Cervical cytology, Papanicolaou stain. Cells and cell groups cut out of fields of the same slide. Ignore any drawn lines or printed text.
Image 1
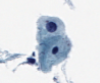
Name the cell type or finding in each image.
Seen here: low-grade squamous intraepithelial lesion (LSIL) (category: epithelial cell abnormality, squamous).
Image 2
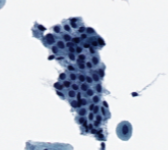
Seen here: endocervical glandular cell(s) (category: normal cellular component).
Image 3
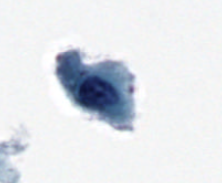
This shows atypical squamous cells, cannot exclude HSIL (ASC-H).
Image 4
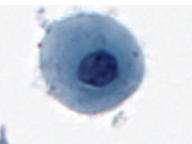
Interpretation: atypical squamous cells of undetermined significance (ASC-US).
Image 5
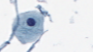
Seen here: intermediate squamous cell(s) (category: normal cellular component).